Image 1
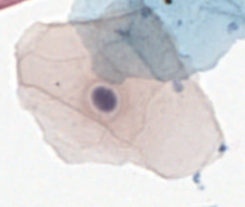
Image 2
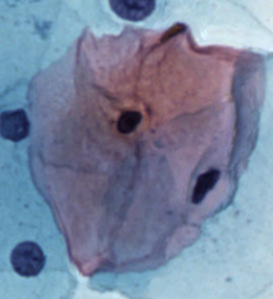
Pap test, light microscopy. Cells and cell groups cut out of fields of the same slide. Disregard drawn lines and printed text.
Image 1: superficial squamous cell(s)
Image 2: superficial squamous cell(s)